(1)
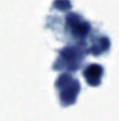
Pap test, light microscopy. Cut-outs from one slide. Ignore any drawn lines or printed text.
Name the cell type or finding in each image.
Polymorphonuclear neutrophil(s).
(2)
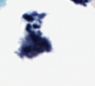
Bacteria morphologically consistent with Actinomyces spp.
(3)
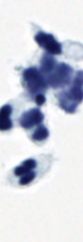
Read as polymorphonuclear neutrophil(s).
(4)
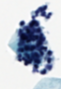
Interpretation: polymorphonuclear neutrophil(s).
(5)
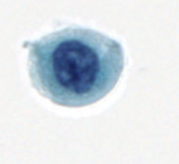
Seen here: parabasal cell(s) (category: normal cellular component).